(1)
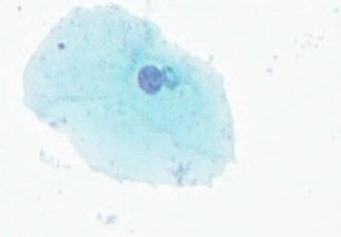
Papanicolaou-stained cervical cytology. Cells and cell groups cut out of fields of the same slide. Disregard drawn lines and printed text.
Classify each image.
This shows intermediate squamous cell(s).
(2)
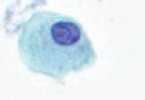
This shows ASC-US.
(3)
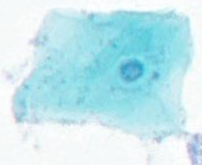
Interpretation: intermediate squamous cell(s).
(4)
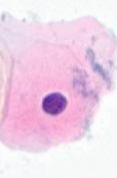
The finding here is keratotic change.